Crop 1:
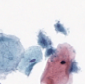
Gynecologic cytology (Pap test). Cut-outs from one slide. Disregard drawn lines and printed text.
Finding: Trichomonas vaginalis
Category: organism
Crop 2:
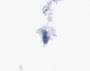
Finding: Trichomonas vaginalis
Category: organism
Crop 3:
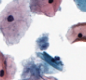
Finding: Trichomonas vaginalis
Category: organism